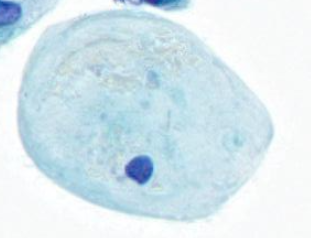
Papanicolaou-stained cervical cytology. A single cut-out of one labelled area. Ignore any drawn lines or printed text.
This shows superficial squamous cell(s).